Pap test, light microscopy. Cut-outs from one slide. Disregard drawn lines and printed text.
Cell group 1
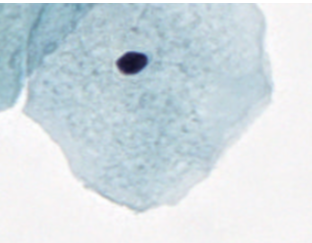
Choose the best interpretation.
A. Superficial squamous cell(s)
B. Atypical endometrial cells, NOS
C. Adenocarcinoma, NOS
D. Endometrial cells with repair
A. Superficial squamous cell(s)
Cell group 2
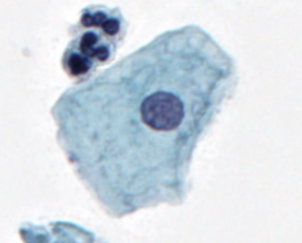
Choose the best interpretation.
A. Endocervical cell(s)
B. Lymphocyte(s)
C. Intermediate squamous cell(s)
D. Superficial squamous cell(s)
C. Intermediate squamous cell(s)
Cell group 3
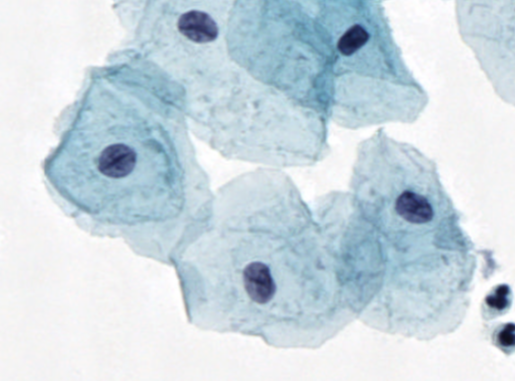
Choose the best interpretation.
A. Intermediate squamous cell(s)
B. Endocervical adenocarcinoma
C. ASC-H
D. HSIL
A. Intermediate squamous cell(s)